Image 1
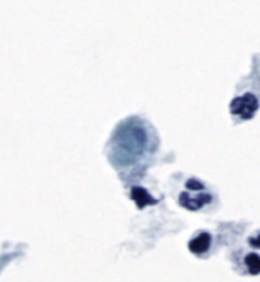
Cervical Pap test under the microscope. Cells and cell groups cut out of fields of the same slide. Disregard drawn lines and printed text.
{"finding": "Trichomonas vaginalis", "category": "organism"}
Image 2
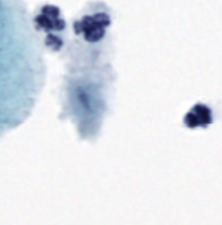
{"finding": "Trichomonas vaginalis", "category": "organism"}
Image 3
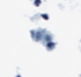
{"finding": "Trichomonas vaginalis", "category": "organism"}
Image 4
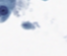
{"finding": "Trichomonas vaginalis", "category": "organism"}
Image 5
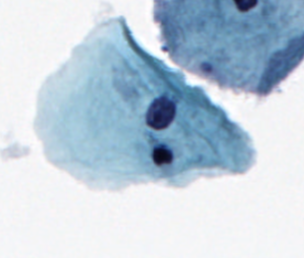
{"finding": "intermediate squamous cell(s)", "category": "normal cellular component"}